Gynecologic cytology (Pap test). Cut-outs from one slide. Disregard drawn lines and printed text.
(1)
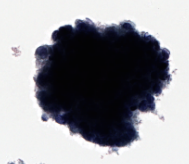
Finding: high-grade squamous intraepithelial lesion (HSIL)
Category: epithelial cell abnormality, squamous
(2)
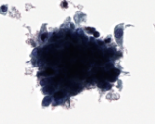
Finding: high-grade squamous intraepithelial lesion (HSIL)
Category: epithelial cell abnormality, squamous